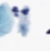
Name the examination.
Papanicolaou-stained cervical cytology.
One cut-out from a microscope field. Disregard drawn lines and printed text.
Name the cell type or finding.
Trichomonas vaginalis. Category: organism.